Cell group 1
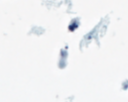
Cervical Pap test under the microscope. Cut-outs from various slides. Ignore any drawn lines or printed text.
Finding: Trichomonas vaginalis
Category: organism
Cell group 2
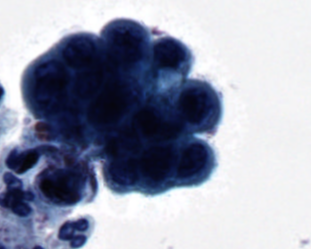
Finding: atypical endocervical cells, favor neoplastic
Category: epithelial cell abnormality, glandular
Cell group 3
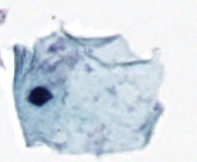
Finding: intermediate squamous cell(s)
Category: normal cellular component